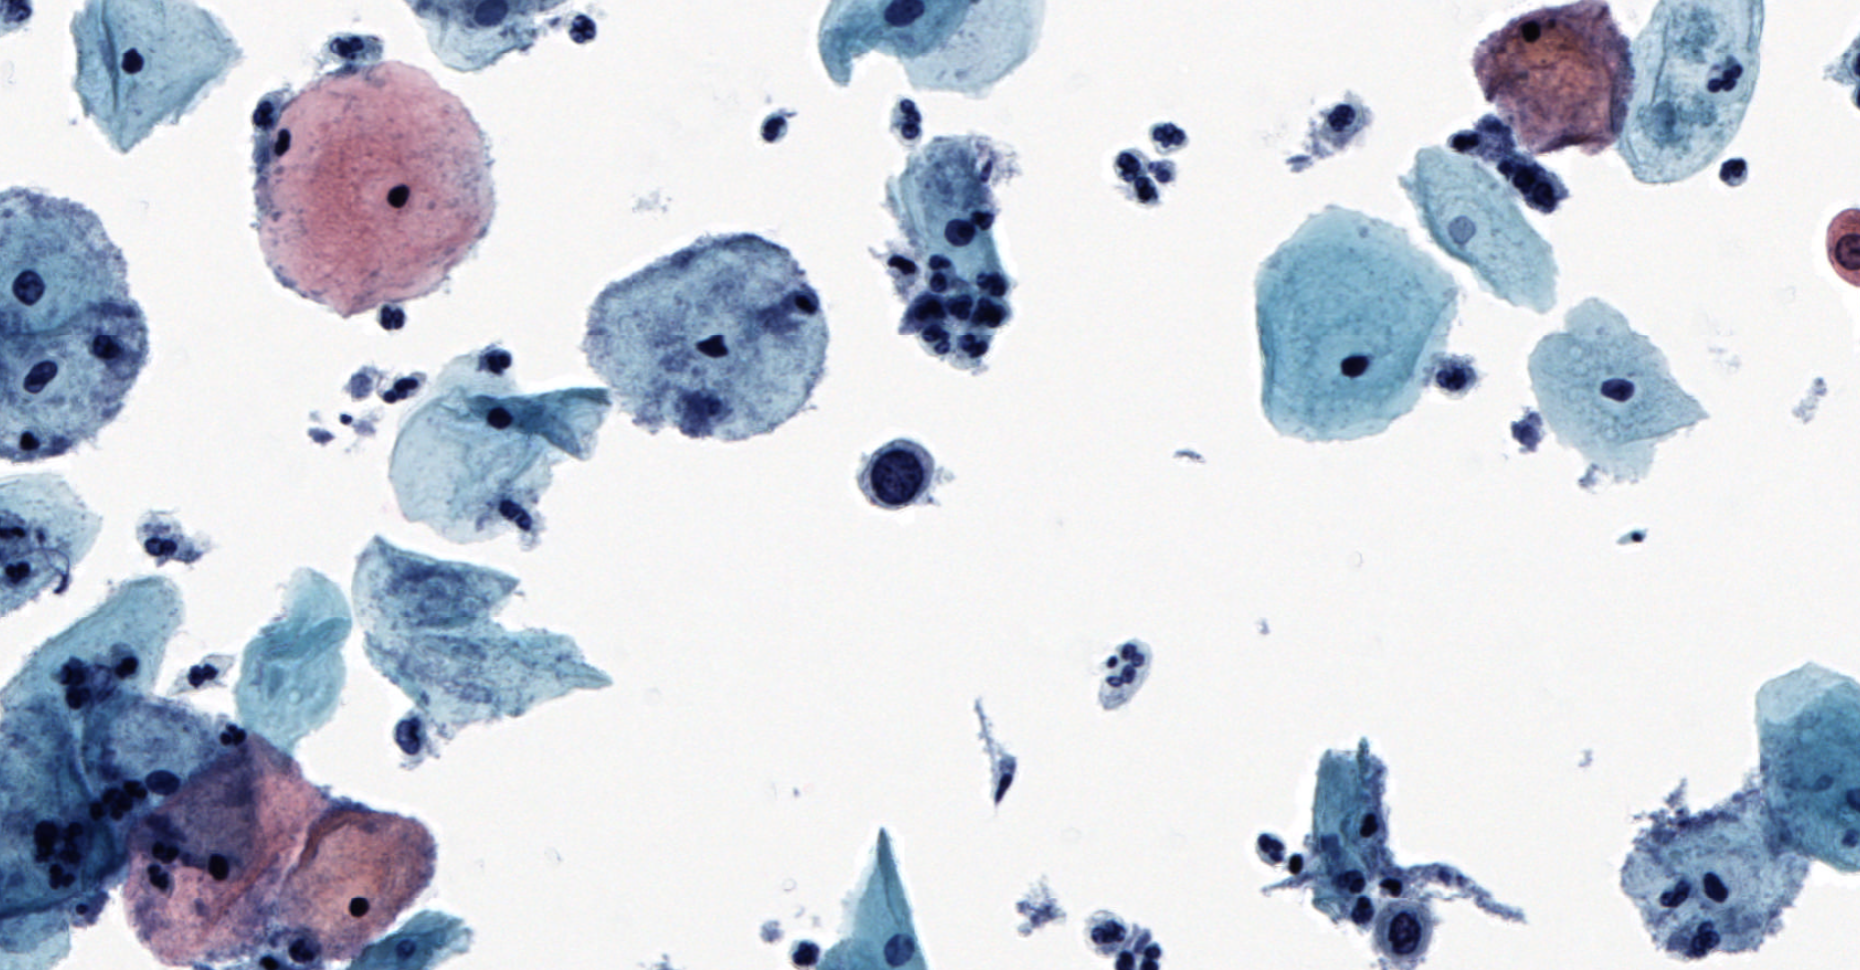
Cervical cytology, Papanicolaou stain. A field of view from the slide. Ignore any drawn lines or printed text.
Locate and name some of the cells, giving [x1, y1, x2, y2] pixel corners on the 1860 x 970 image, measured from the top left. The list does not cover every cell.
- [569, 210, 839, 470]: Gardnerella vaginalis (shift in flora suggestive of bacterial vaginosis)
- [826, 398, 962, 542]: ASC-H